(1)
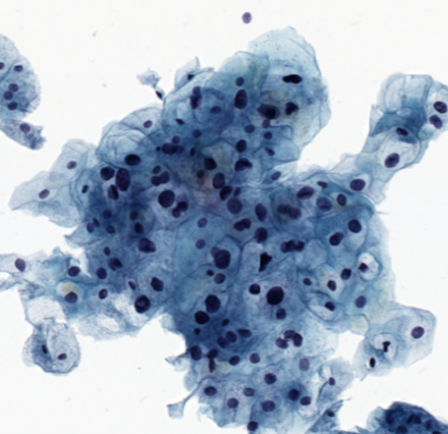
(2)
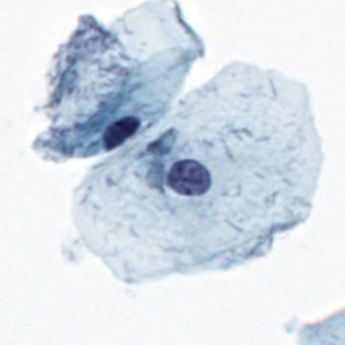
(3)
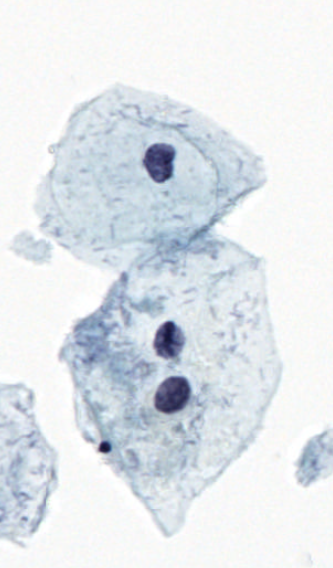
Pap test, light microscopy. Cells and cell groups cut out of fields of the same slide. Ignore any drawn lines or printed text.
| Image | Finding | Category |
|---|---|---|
| 1 | low-grade squamous intraepithelial lesion (LSIL) | epithelial cell abnormality, squamous |
| 2 | intermediate squamous cell(s) | normal cellular component |
| 3 | intermediate squamous cell(s) | normal cellular component |